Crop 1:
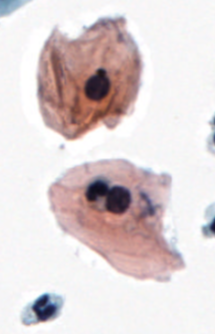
Cervical Pap test under the microscope.
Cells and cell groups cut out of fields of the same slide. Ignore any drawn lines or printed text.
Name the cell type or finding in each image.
Superficial squamous cell(s). Category: normal cellular component.
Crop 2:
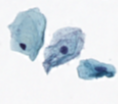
Intermediate squamous cell(s).
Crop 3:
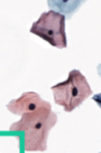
Read as superficial squamous cell(s).
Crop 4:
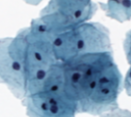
Read as intermediate squamous cell(s).